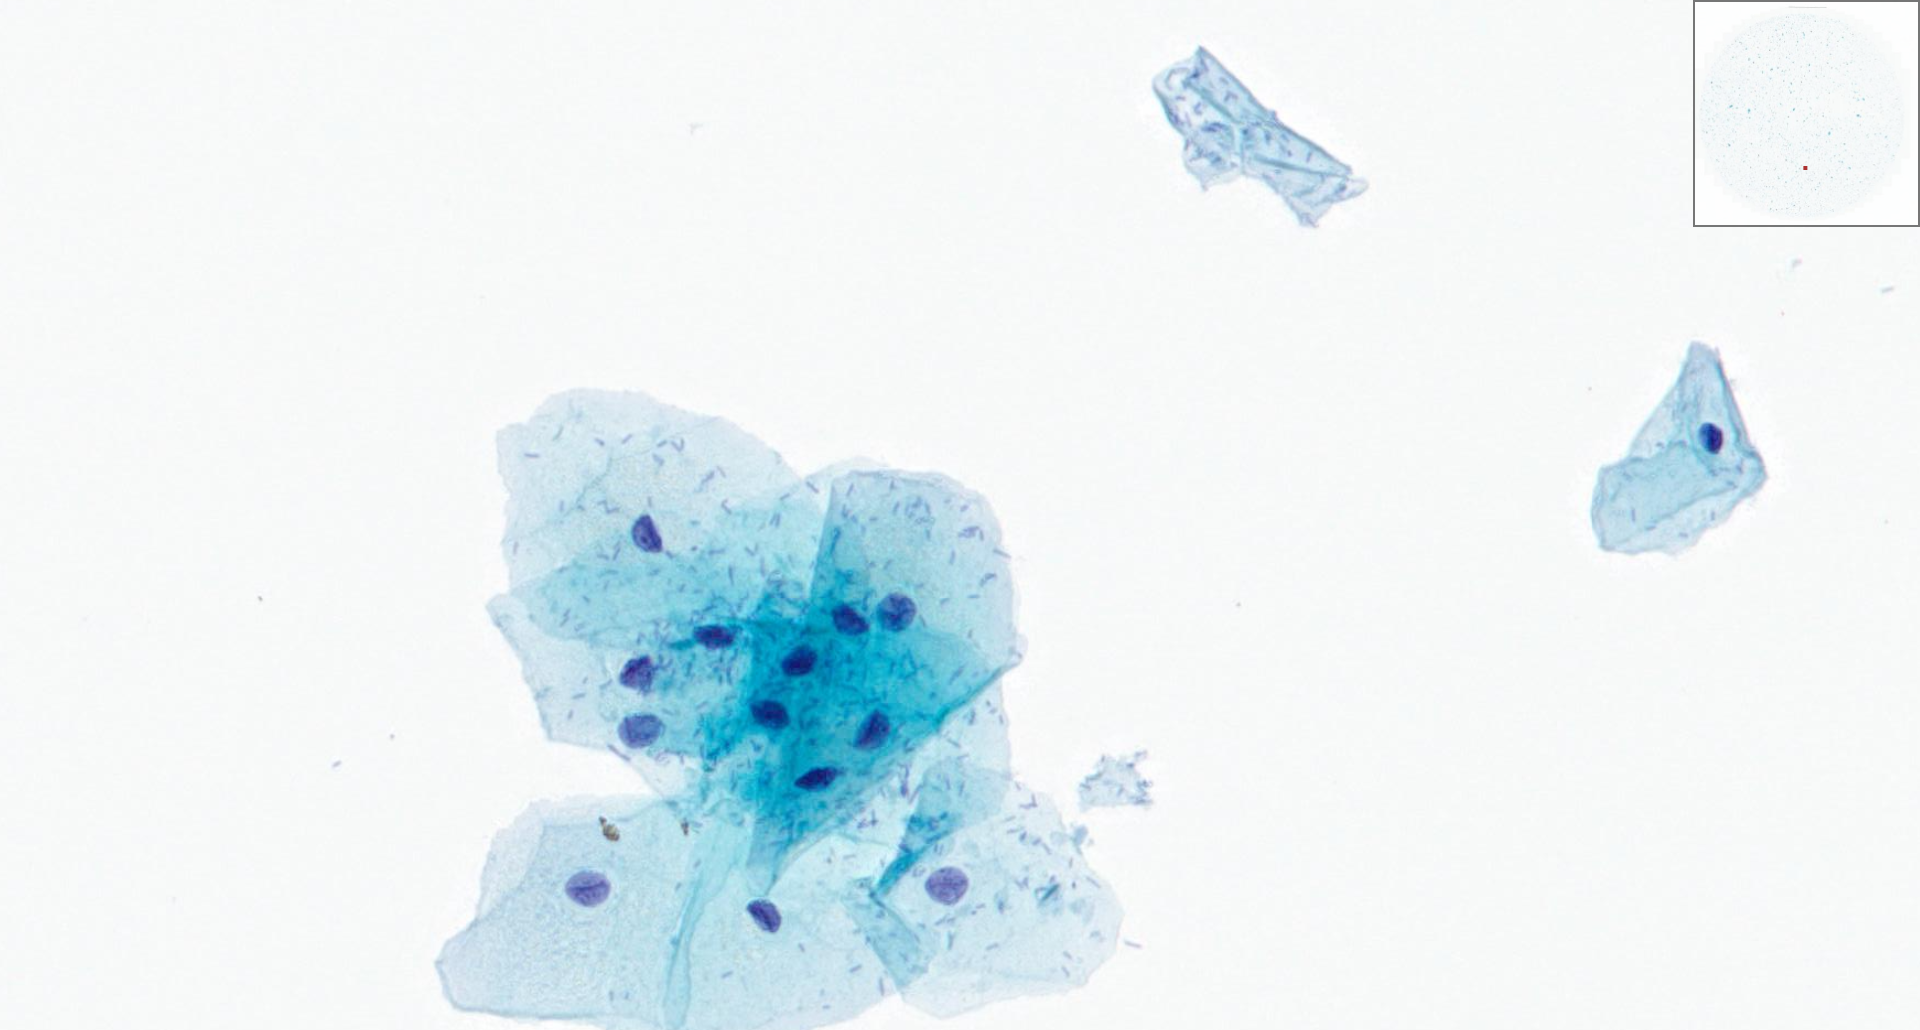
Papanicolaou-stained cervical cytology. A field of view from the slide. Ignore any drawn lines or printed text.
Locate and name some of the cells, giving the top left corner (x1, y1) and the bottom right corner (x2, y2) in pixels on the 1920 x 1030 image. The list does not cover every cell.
Intermediate squamous cell(s) at x1=412, y1=363, x2=1285, y2=1022
Superficial squamous cell(s) at x1=1554, y1=290, x2=1840, y2=593